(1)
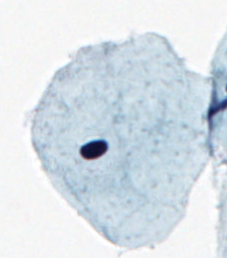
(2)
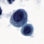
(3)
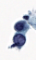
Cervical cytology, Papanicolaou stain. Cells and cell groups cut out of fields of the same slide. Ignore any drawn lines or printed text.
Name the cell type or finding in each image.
Image 1: superficial squamous cell(s)
Image 2: high-grade squamous intraepithelial lesion (HSIL)
Image 3: high-grade squamous intraepithelial lesion (HSIL)